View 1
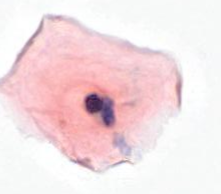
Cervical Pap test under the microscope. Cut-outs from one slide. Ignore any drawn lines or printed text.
Superficial squamous cell(s).
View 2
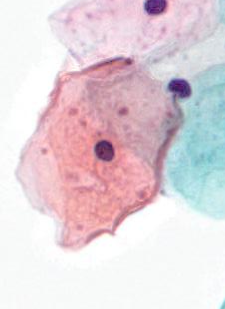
Superficial squamous cell(s).
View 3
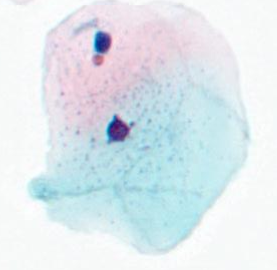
Seen here: superficial squamous cell(s) (category: normal cellular component).
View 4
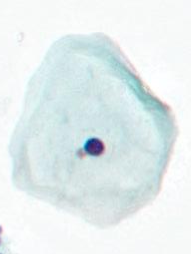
The finding here is superficial squamous cell(s).
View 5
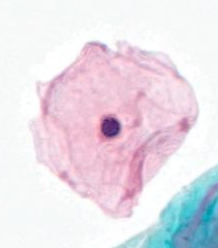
The finding here is superficial squamous cell(s).